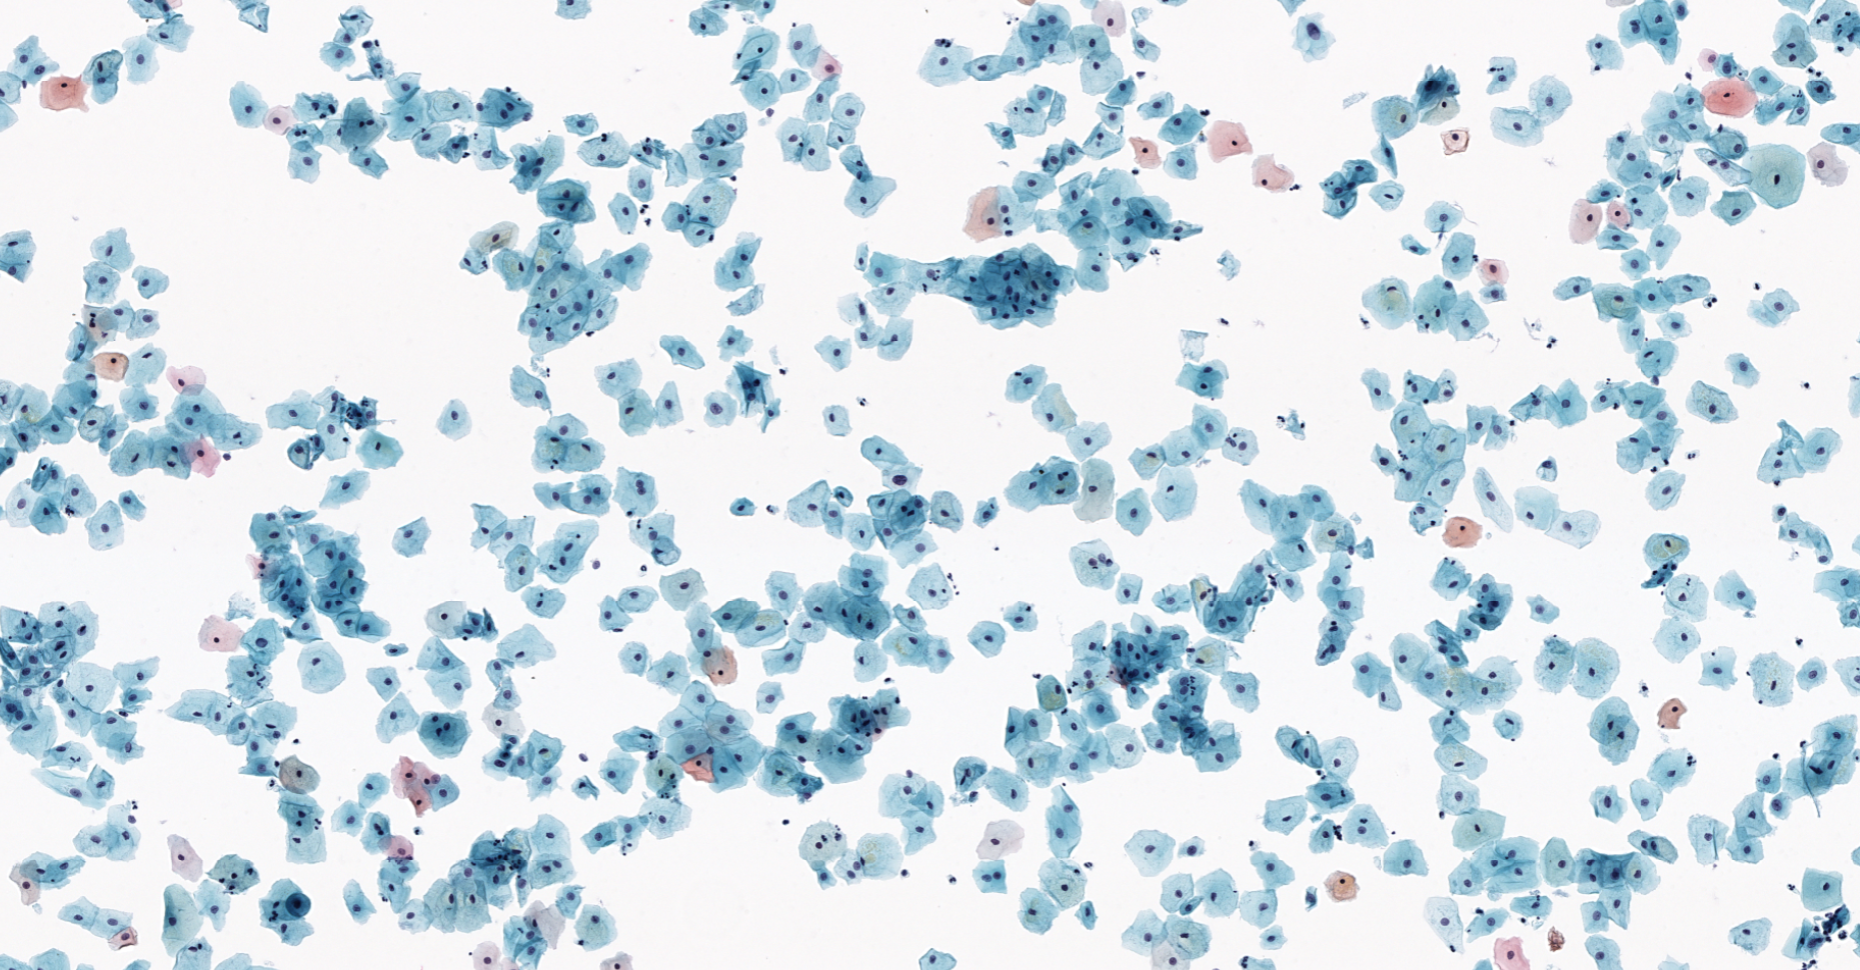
Gynecologic cytology (Pap test).
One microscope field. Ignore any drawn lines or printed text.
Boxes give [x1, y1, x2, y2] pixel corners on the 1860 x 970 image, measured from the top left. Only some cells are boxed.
- [693, 388, 749, 431]: ASC-US
- [881, 455, 931, 515]: ASC-US